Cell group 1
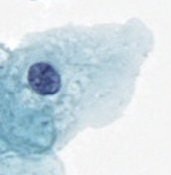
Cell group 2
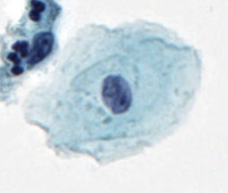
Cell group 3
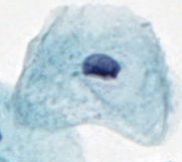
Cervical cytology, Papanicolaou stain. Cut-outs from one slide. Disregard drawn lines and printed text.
{"cell_group_1": "intermediate squamous cell(s)", "cell_group_2": "intermediate squamous cell(s)", "cell_group_3": "intermediate squamous cell(s)"}